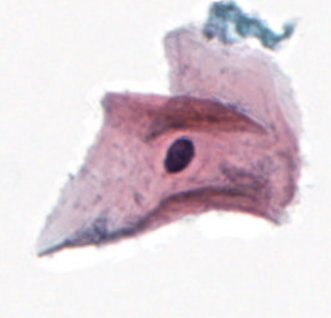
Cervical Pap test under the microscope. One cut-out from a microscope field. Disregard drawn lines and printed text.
The finding here is superficial squamous cell(s).